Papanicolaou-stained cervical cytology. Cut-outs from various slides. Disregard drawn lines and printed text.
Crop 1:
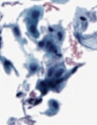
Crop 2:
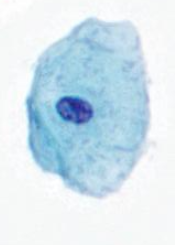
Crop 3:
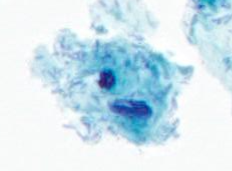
Crop 1: squamous metaplasia
Crop 2: superficial squamous cell(s)
Crop 3: superficial squamous cell(s)